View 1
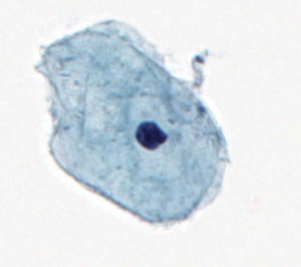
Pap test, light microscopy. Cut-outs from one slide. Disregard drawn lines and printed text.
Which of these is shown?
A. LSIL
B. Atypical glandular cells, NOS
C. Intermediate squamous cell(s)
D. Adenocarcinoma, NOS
C. Intermediate squamous cell(s)
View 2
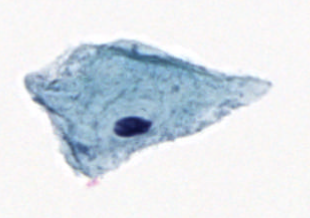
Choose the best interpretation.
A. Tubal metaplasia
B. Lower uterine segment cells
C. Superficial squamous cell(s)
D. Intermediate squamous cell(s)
D. Intermediate squamous cell(s)